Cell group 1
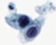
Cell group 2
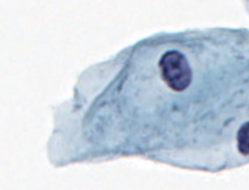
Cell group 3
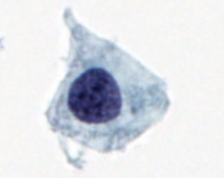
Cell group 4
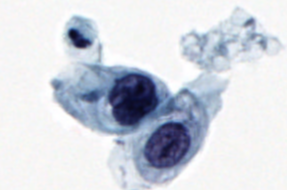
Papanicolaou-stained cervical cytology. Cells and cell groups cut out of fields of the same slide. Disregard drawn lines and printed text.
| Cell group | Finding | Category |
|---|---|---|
| 1 | ASC-H | epithelial cell abnormality, squamous |
| 2 | intermediate squamous cell(s) | normal cellular component |
| 3 | LSIL | epithelial cell abnormality, squamous |
| 4 | ASC-H | epithelial cell abnormality, squamous |